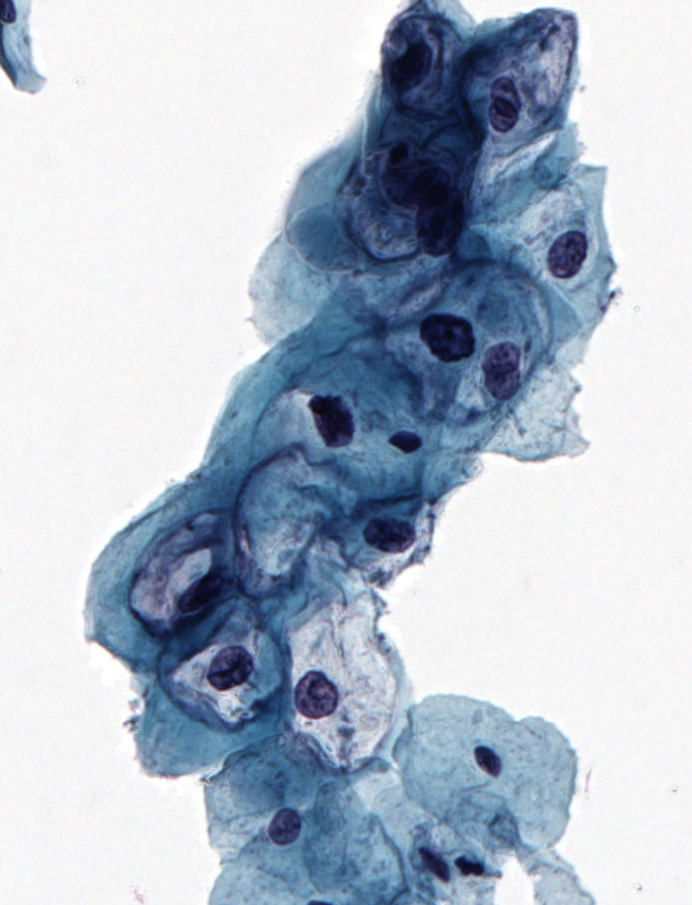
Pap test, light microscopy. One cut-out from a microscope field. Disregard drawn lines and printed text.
Read as LSIL.